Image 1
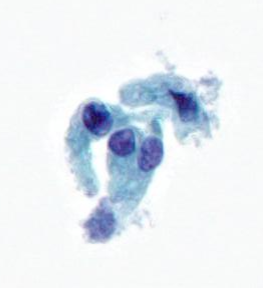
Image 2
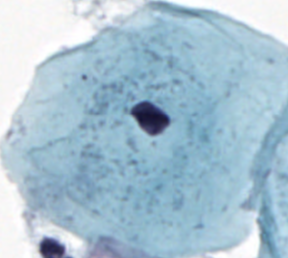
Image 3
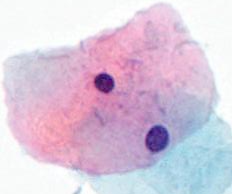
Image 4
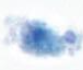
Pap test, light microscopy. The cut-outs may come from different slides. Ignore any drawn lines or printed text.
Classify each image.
Image 1: endocervical cell(s)
Image 2: superficial squamous cell(s)
Image 3: superficial squamous cell(s)
Image 4: Trichomonas vaginalis